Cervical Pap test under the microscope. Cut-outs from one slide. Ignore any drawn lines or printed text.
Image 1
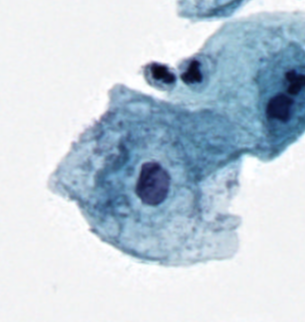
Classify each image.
This shows intermediate squamous cell(s).
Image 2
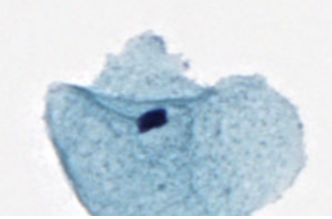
Seen here: superficial squamous cell(s) (category: normal cellular component).
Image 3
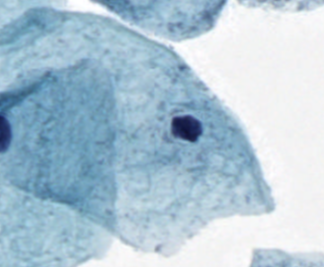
Read as superficial squamous cell(s).
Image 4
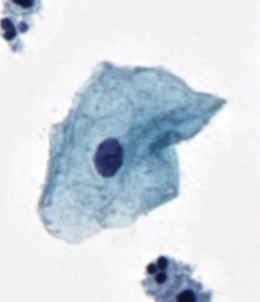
Seen here: intermediate squamous cell(s) (category: normal cellular component).
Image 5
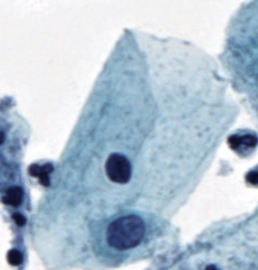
Interpretation: superficial squamous cell(s).
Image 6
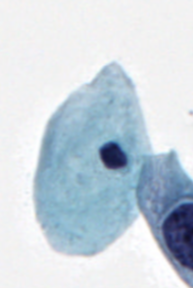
Read as intermediate squamous cell(s).
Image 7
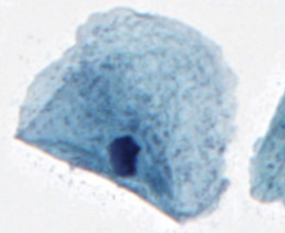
The finding here is intermediate squamous cell(s).
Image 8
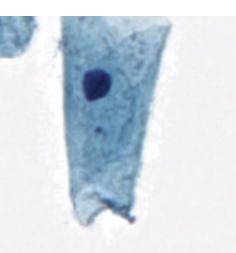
Interpretation: intermediate squamous cell(s).